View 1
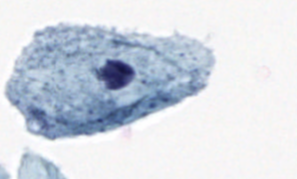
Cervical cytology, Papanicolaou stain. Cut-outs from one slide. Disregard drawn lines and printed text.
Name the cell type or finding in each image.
Intermediate squamous cell(s).
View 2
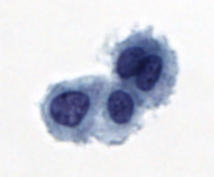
Squamous metaplasia. Category: non-neoplastic finding.
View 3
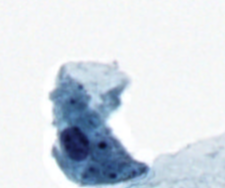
The finding here is intermediate squamous cell(s).
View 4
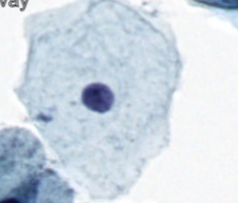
Seen here: intermediate squamous cell(s) (category: normal cellular component).
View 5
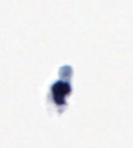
This shows neutrophil(s).
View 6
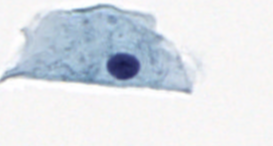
The finding here is intermediate squamous cell(s).
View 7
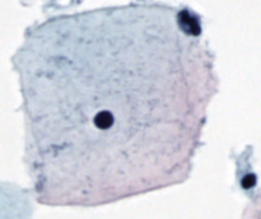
Seen here: superficial squamous cell(s) (category: normal cellular component).
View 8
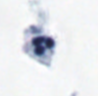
Read as neutrophil(s).